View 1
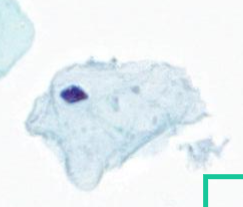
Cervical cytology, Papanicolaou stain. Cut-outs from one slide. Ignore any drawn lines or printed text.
This shows superficial squamous cell(s).
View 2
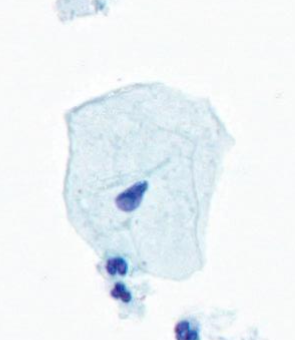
Interpretation: intermediate squamous cell(s).
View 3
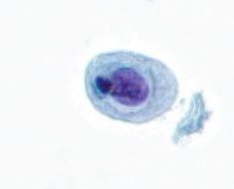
Read as atypical squamous cells of undetermined significance (ASC-US).
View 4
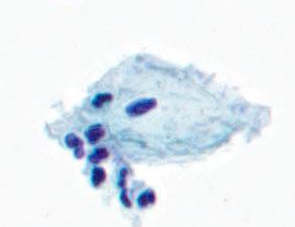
Interpretation: superficial squamous cell(s).
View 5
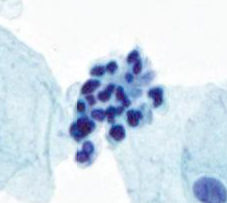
The finding here is neutrophil(s).
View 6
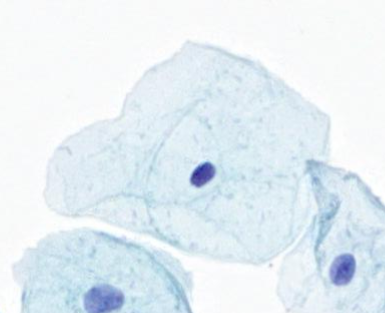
Intermediate squamous cell(s). Category: normal cellular component.